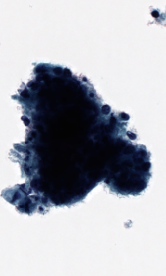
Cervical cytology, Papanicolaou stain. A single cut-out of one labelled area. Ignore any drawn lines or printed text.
Atypical glandular cells, not otherwise specified (AGC-NOS). Category: epithelial cell abnormality, glandular.